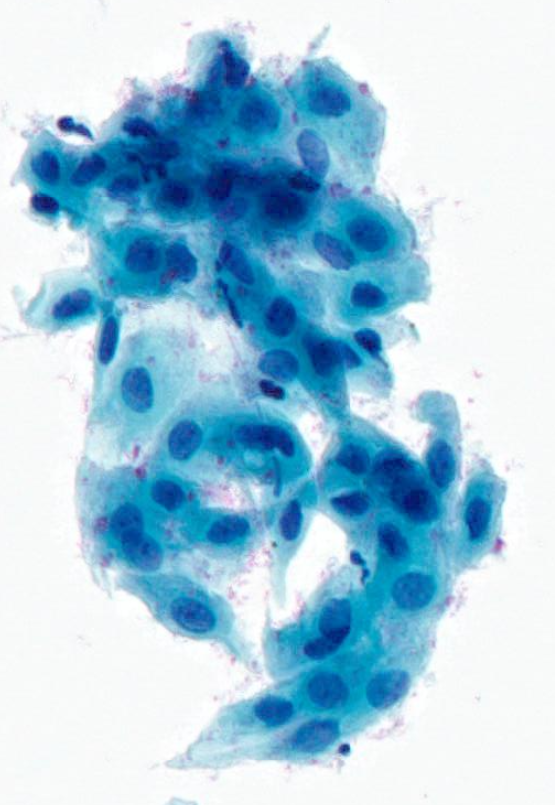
Papanicolaou-stained cervical cytology.
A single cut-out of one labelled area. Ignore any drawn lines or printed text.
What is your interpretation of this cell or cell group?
The finding here is squamous metaplasia.